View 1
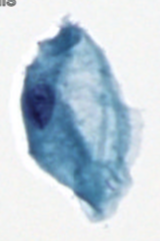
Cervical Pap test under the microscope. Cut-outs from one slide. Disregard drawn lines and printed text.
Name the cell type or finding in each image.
This shows intermediate squamous cell(s).
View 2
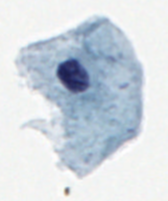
Read as intermediate squamous cell(s).
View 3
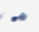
Trichomonas vaginalis.
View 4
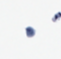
This shows Trichomonas vaginalis.
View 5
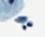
This shows Trichomonas vaginalis.